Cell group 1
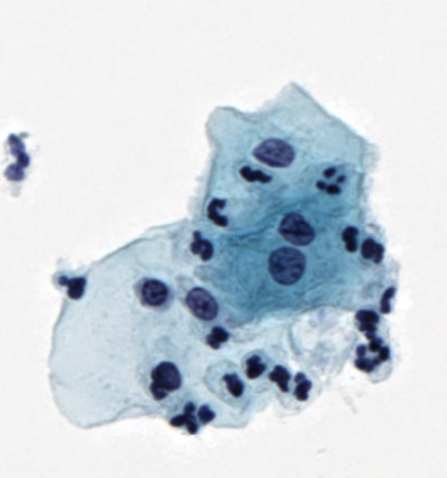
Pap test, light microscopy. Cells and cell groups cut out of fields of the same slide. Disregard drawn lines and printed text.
Finding: intermediate squamous cell(s)
Category: normal cellular component
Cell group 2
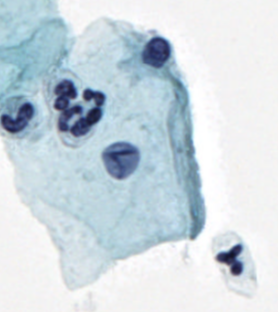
Finding: intermediate squamous cell(s)
Category: normal cellular component